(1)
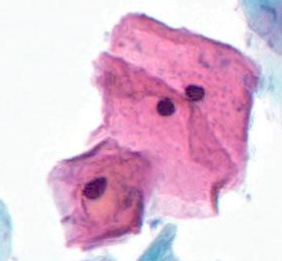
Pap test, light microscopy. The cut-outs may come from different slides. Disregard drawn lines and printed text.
Interpretation: superficial squamous cell(s).
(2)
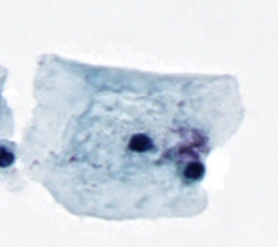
Superficial squamous cell(s). Category: normal cellular component.
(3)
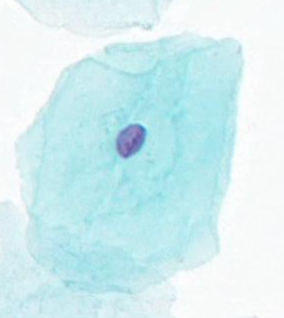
This shows intermediate squamous cell(s).
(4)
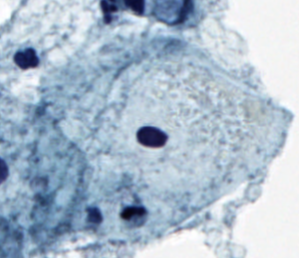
Interpretation: superficial squamous cell(s).
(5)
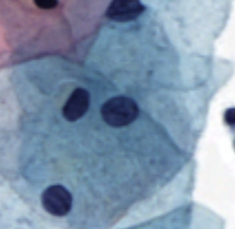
The finding here is intermediate squamous cell(s).
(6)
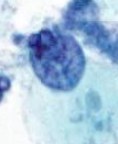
Read as LSIL.
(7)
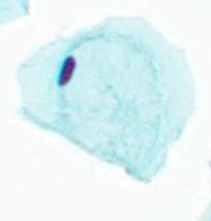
The finding here is superficial squamous cell(s).
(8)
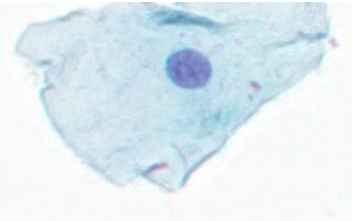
Interpretation: intermediate squamous cell(s).